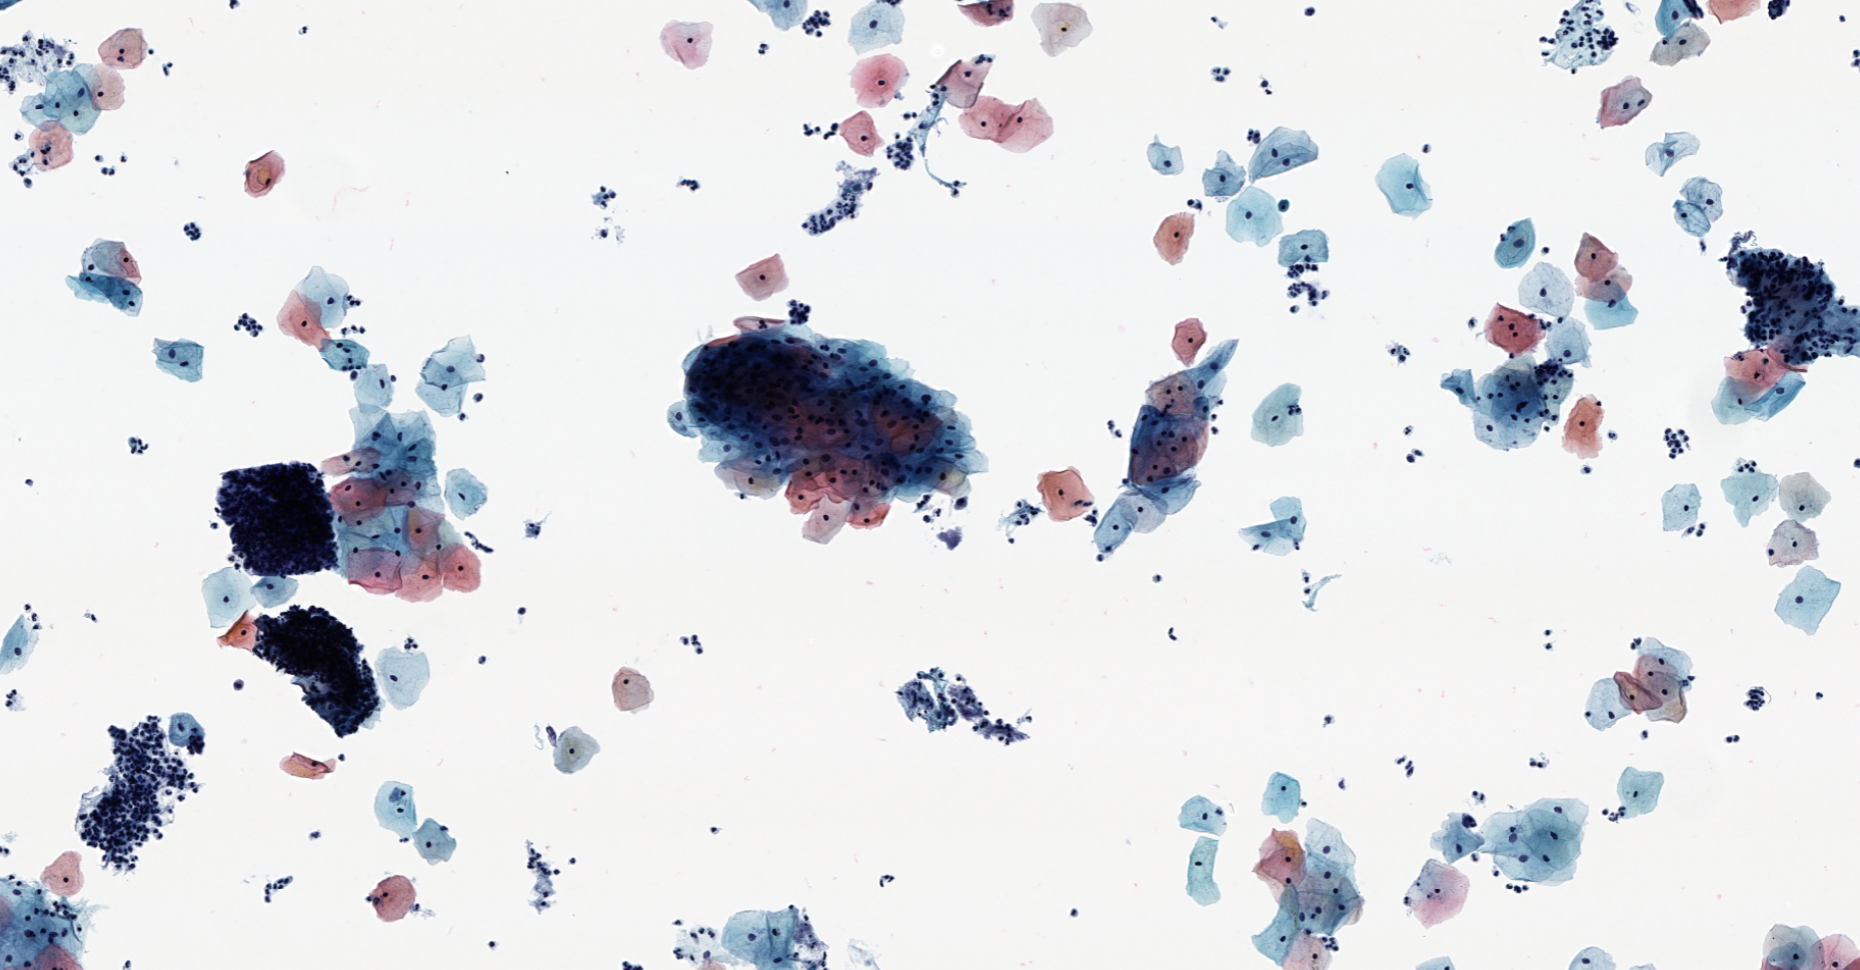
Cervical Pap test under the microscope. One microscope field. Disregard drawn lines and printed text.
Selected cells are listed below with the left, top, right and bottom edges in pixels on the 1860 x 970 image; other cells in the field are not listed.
- left=627, top=305, right=1031, bottom=560: intermediate squamous cell(s)
- left=1487, top=209, right=1549, bottom=284: parabasal cell(s)